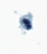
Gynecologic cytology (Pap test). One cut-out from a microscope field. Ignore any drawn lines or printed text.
Interpretation: neutrophil(s).